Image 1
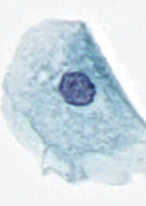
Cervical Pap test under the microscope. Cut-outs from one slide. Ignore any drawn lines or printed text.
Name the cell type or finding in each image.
Seen here: intermediate squamous cell(s) (category: normal cellular component).
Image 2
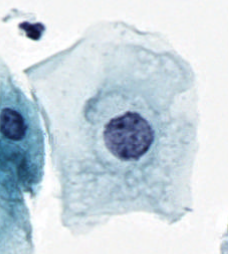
Interpretation: intermediate squamous cell(s).
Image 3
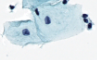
The finding here is intermediate squamous cell(s).
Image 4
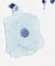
Intermediate squamous cell(s). Category: normal cellular component.